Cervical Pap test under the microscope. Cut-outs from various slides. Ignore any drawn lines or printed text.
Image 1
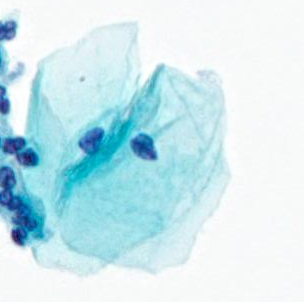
Intermediate squamous cell(s). Category: normal cellular component.
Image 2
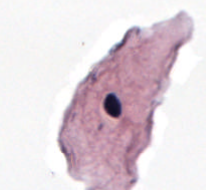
Seen here: superficial squamous cell(s) (category: normal cellular component).
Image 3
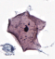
This shows superficial squamous cell(s).
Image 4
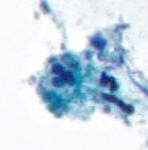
Read as neutrophil(s).